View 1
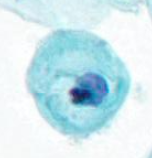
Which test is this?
Pap test, light microscopy.
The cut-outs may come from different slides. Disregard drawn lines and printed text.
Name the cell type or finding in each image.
This shows squamous metaplasia.
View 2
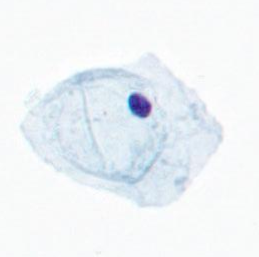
Read as superficial squamous cell(s).
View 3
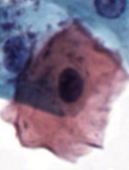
Interpretation: ASC-US.